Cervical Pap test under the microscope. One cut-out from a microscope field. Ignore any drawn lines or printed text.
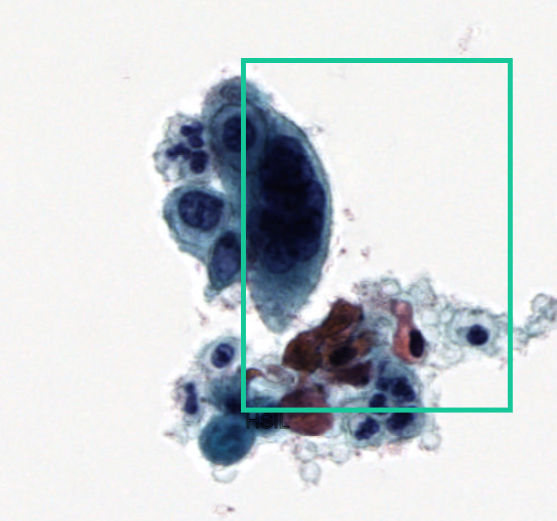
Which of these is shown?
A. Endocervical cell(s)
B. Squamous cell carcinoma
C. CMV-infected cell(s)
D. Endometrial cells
B. Squamous cell carcinoma